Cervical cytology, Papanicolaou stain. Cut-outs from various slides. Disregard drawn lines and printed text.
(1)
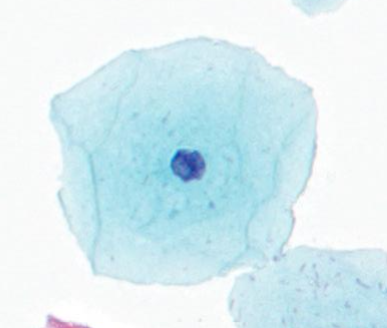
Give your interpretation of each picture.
The finding here is intermediate squamous cell(s).
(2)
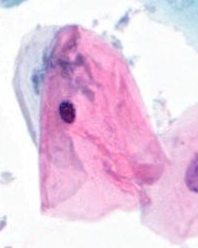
This shows superficial squamous cell(s).
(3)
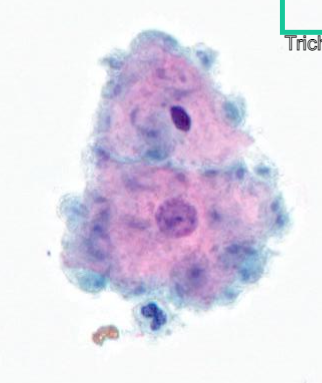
Read as Trichomonas vaginalis.
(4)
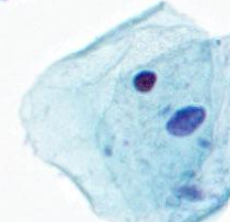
Read as superficial squamous cell(s).
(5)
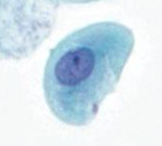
Interpretation: squamous metaplasia.